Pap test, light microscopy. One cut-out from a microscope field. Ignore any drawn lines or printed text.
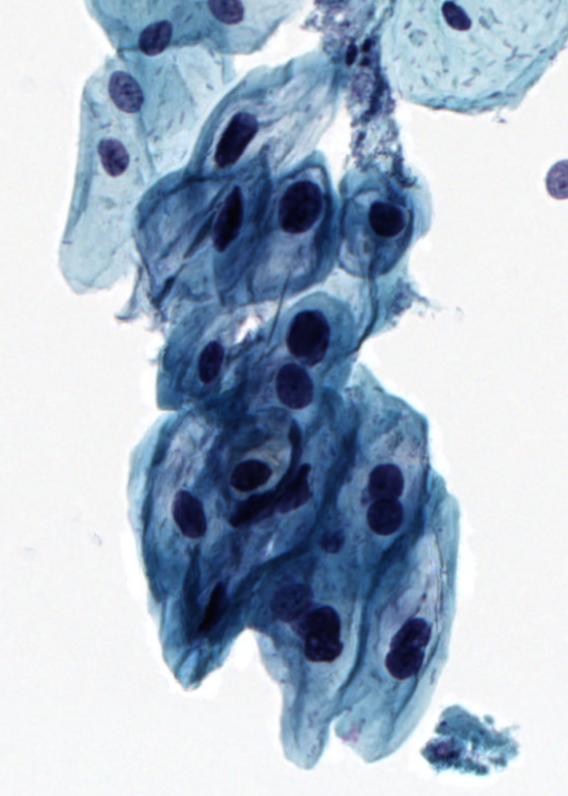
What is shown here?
The finding here is low-grade squamous intraepithelial lesion (LSIL).